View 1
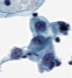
Papanicolaou-stained cervical cytology.
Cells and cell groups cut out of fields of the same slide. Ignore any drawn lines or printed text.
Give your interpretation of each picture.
Interpretation: squamous cell(s) with repair.
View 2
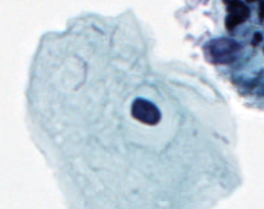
Seen here: superficial squamous cell(s) (category: normal cellular component).
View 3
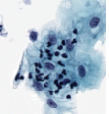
This shows neutrophil(s).